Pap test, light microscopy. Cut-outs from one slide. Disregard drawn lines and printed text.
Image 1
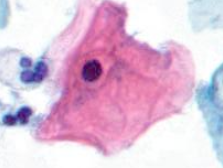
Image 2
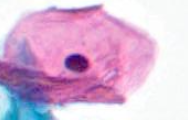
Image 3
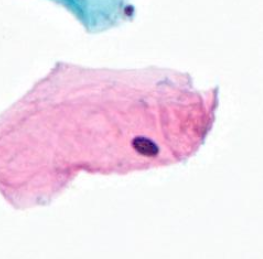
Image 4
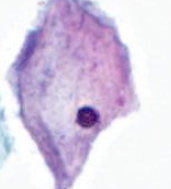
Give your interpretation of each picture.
Image 1: superficial squamous cell(s)
Image 2: superficial squamous cell(s)
Image 3: superficial squamous cell(s)
Image 4: Gardnerella vaginalis